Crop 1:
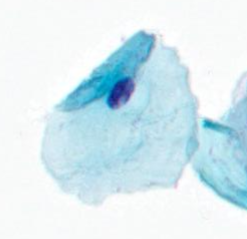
Cervical Pap test under the microscope.
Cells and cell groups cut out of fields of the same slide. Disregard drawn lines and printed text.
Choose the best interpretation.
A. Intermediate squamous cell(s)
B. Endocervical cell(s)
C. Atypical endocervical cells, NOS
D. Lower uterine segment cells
A. Intermediate squamous cell(s)
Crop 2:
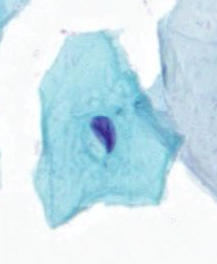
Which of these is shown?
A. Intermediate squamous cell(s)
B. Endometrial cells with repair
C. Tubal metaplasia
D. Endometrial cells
A. Intermediate squamous cell(s)
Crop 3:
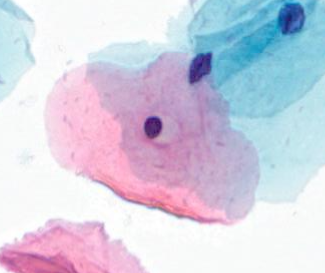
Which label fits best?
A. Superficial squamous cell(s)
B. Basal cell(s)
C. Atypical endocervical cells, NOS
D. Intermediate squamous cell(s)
A. Superficial squamous cell(s)